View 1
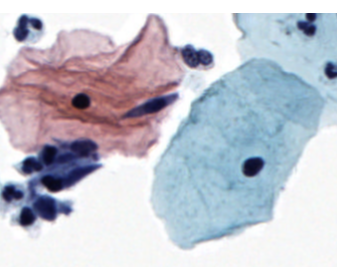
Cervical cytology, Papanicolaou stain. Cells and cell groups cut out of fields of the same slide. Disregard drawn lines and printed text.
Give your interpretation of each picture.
This shows superficial squamous cell(s).
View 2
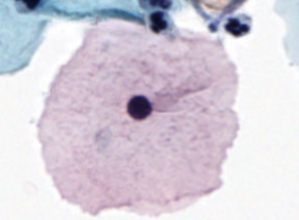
Seen here: superficial squamous cell(s) (category: normal cellular component).
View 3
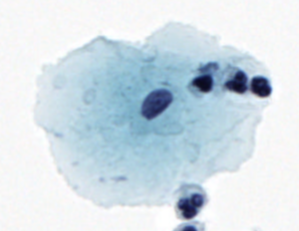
Seen here: intermediate squamous cell(s) (category: normal cellular component).
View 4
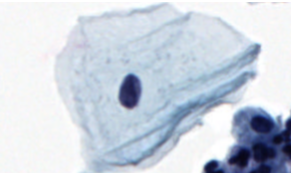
Intermediate squamous cell(s). Category: normal cellular component.
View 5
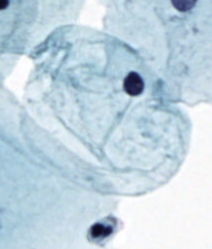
Superficial squamous cell(s). Category: normal cellular component.
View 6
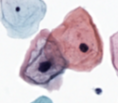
Interpretation: low-grade squamous intraepithelial lesion (LSIL).